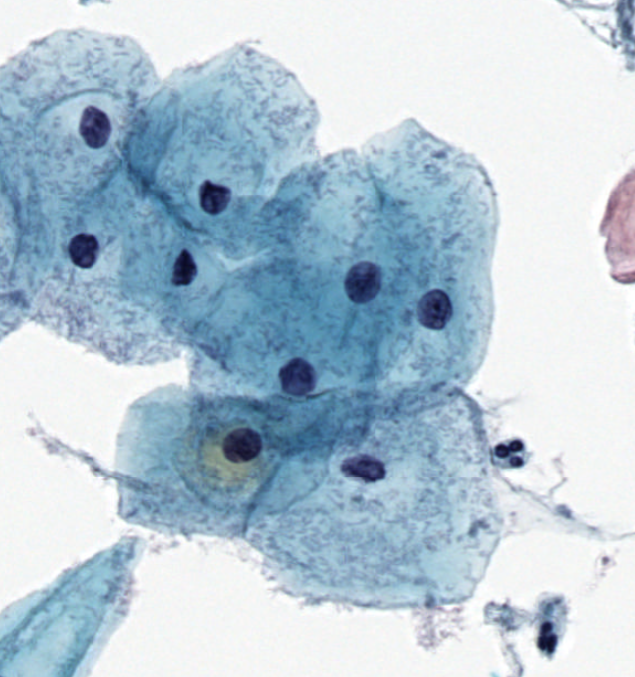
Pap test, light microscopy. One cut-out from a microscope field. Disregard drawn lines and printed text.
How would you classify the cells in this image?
Interpretation: intermediate squamous cell(s).